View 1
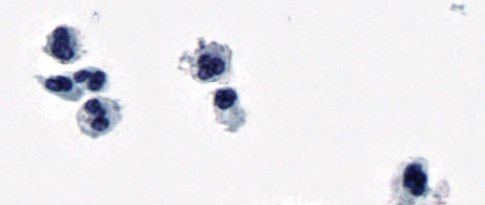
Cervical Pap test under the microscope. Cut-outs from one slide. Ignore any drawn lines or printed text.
Finding: polymorphonuclear neutrophil(s)
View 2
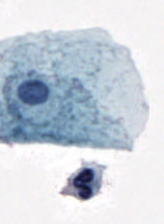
Finding: intermediate squamous cell(s)
Category: normal cellular component
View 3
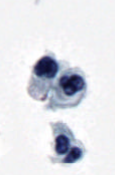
Finding: polymorphonuclear neutrophil(s)
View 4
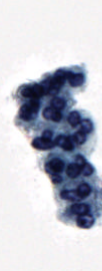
Finding: polymorphonuclear neutrophil(s)
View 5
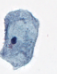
Finding: intermediate squamous cell(s)
Category: normal cellular component
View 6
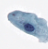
Finding: intermediate squamous cell(s)
Category: normal cellular component